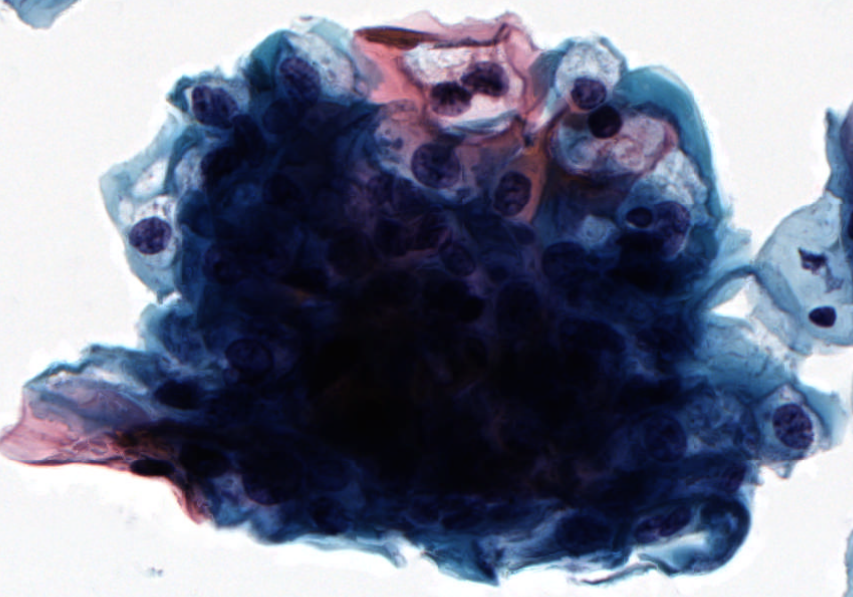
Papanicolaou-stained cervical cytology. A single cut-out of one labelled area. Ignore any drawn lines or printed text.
Finding: low-grade squamous intraepithelial lesion (LSIL)
Category: epithelial cell abnormality, squamous